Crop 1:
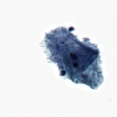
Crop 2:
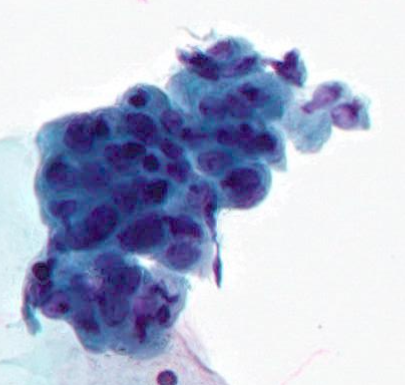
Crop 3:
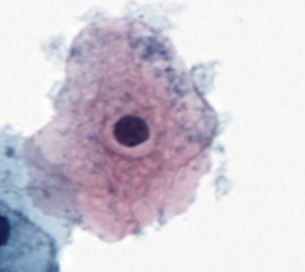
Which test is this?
Cervical cytology, Papanicolaou stain.
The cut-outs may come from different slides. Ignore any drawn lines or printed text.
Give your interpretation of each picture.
Crop 1: shift in flora suggestive of bacterial vaginosis
Crop 2: endocervical glandular cell(s)
Crop 3: shift in flora suggestive of bacterial vaginosis